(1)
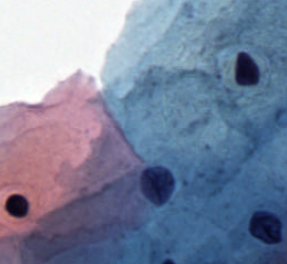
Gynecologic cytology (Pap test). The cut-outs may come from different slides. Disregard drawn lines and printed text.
Finding: intermediate squamous cell(s)
Category: normal cellular component
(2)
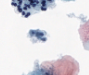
Finding: Trichomonas vaginalis
Category: organism
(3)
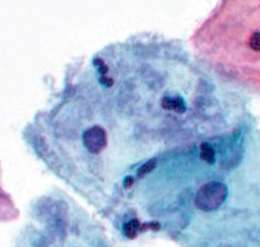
Finding: shift in flora suggestive of bacterial vaginosis
Category: organism
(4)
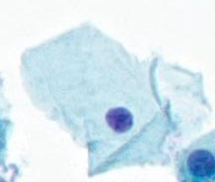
Finding: intermediate squamous cell(s)
Category: normal cellular component
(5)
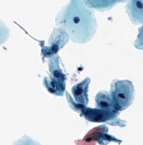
Finding: fungal organisms morphologically consistent with Candida spp.
Category: organism